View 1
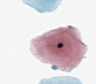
Pap test, light microscopy.
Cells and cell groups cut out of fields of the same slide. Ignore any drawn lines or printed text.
{"finding": "superficial squamous cell(s)", "category": "normal cellular component"}
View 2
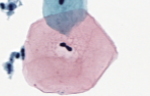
{"finding": "superficial squamous cell(s)", "category": "normal cellular component"}
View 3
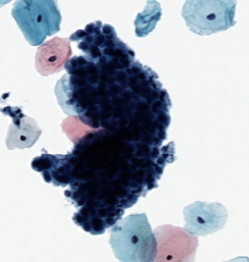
{"finding": "endometrial cells"}
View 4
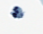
{"finding": "neutrophil(s)"}
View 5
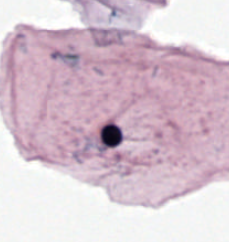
{"finding": "superficial squamous cell(s)", "category": "normal cellular component"}
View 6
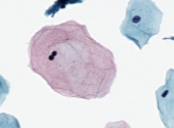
{"finding": "superficial squamous cell(s)", "category": "normal cellular component"}
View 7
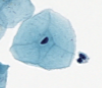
{"finding": "superficial squamous cell(s)", "category": "normal cellular component"}
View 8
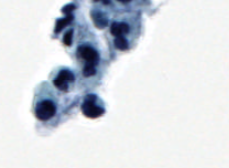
{"finding": "neutrophil(s)"}